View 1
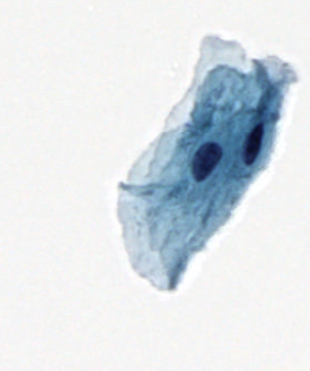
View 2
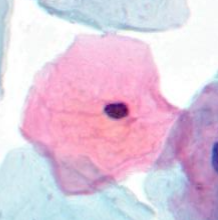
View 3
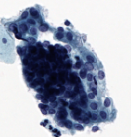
Cervical Pap test under the microscope.
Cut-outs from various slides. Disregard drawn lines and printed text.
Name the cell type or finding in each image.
View 1: intermediate squamous cell(s)
View 2: superficial squamous cell(s)
View 3: high-grade squamous intraepithelial lesion (HSIL)